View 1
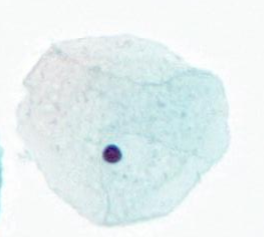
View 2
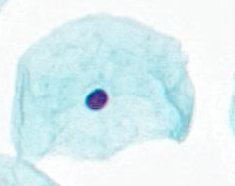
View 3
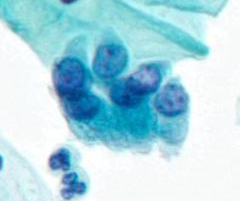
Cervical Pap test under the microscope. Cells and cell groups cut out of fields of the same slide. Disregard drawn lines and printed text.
View 1: superficial squamous cell(s)
View 2: superficial squamous cell(s)
View 3: endocervical glandular cell(s)